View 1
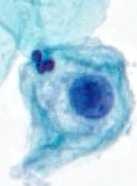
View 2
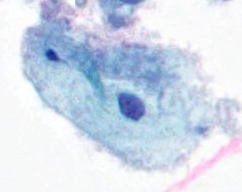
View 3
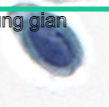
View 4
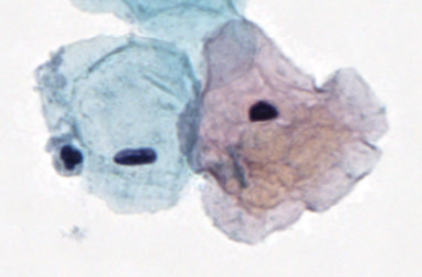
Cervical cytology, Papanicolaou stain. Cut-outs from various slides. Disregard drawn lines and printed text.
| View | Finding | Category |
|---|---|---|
| 1 | low-grade squamous intraepithelial lesion (LSIL) | epithelial cell abnormality, squamous |
| 2 | intermediate squamous cell(s) | normal cellular component |
| 3 | parabasal cell(s) | normal cellular component |
| 4 | superficial squamous cell(s) | normal cellular component |